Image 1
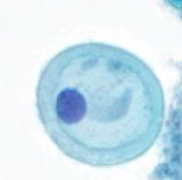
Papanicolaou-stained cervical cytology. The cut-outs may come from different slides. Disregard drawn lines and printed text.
Parabasal cell(s).
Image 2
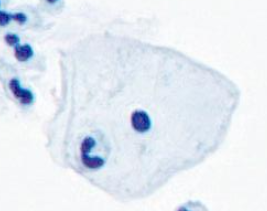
Read as superficial squamous cell(s).
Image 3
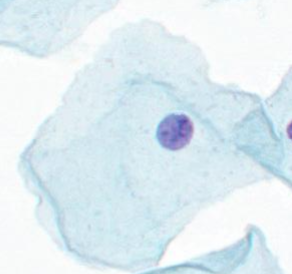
Interpretation: intermediate squamous cell(s).
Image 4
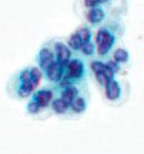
Read as polymorphonuclear neutrophil(s).
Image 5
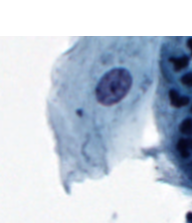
Read as intermediate squamous cell(s).